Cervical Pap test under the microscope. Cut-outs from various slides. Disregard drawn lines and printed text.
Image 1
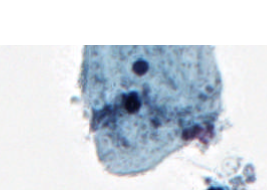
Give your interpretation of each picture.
Interpretation: superficial squamous cell(s).
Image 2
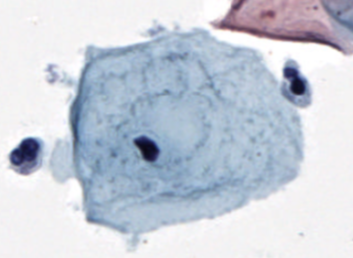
Interpretation: superficial squamous cell(s).
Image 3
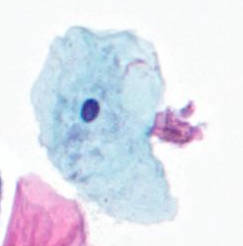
Superficial squamous cell(s).
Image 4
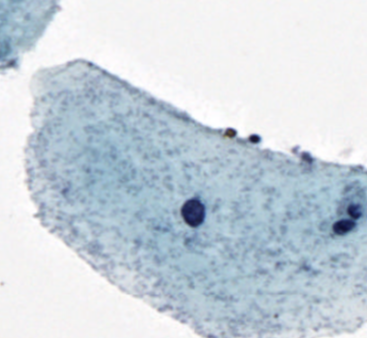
Read as superficial squamous cell(s).
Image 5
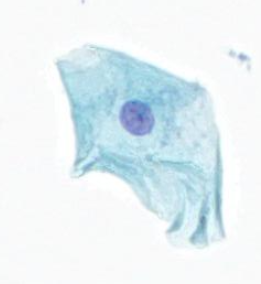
This shows intermediate squamous cell(s).
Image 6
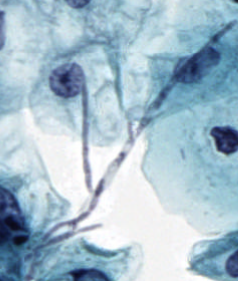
Seen here: Candida spp. (category: organism).
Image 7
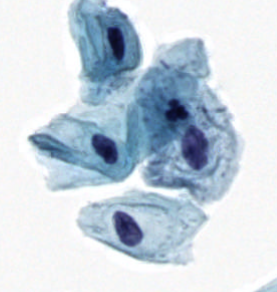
Seen here: intermediate squamous cell(s) (category: normal cellular component).
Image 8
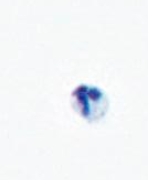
This shows neutrophil(s).